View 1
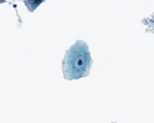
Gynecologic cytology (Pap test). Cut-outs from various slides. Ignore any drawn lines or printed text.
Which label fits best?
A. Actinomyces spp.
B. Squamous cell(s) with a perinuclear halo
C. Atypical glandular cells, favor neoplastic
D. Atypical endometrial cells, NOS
B. Squamous cell(s) with a perinuclear halo
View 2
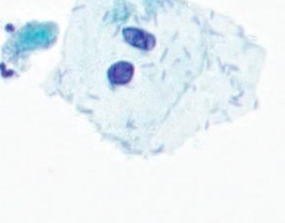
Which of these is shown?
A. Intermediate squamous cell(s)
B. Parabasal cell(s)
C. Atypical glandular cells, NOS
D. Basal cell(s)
A. Intermediate squamous cell(s)
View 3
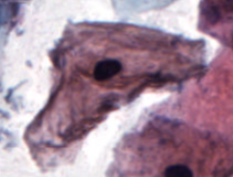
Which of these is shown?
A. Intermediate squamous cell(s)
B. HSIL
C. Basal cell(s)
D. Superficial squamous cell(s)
D. Superficial squamous cell(s)